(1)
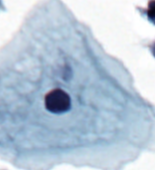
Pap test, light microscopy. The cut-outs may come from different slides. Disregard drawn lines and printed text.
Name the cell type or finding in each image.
Superficial squamous cell(s). Category: normal cellular component.
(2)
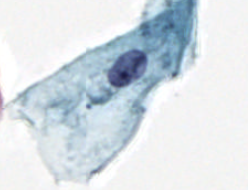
The finding here is intermediate squamous cell(s).
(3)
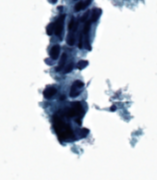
Atypical endocervical cells, not otherwise specified.
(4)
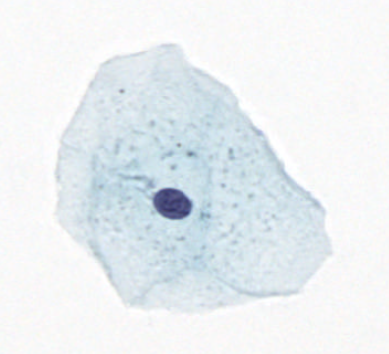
Read as intermediate squamous cell(s).
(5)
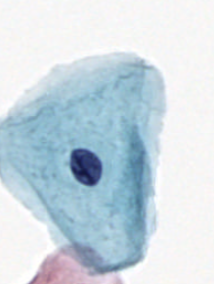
Intermediate squamous cell(s). Category: normal cellular component.
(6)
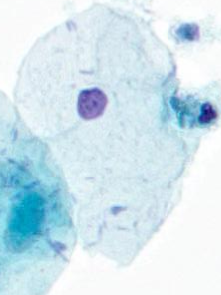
Interpretation: intermediate squamous cell(s).